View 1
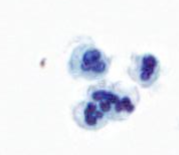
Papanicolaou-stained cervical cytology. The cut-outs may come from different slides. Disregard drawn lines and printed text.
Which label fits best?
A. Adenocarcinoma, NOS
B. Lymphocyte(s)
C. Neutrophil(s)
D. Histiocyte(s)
C. Neutrophil(s)
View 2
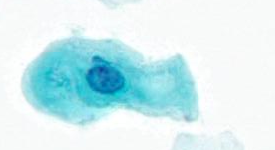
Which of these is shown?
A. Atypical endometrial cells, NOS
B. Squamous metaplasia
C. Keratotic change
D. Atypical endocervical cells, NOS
B. Squamous metaplasia